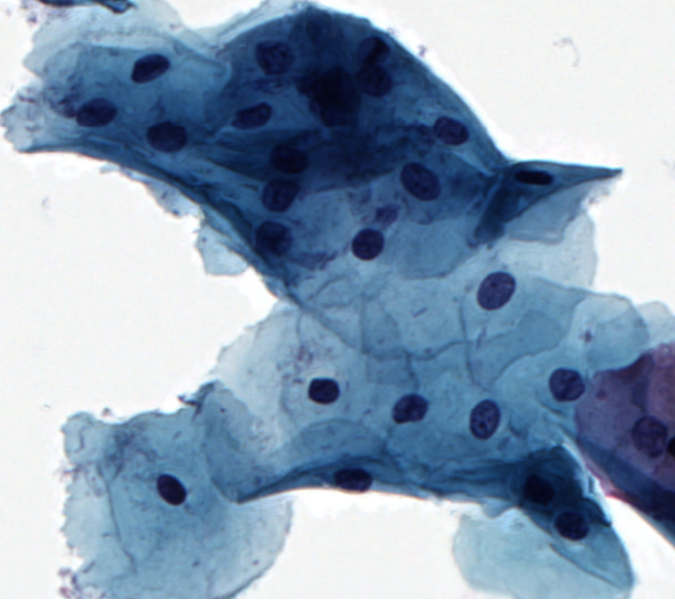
Cervical Pap test under the microscope.
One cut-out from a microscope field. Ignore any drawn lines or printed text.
Intermediate squamous cell(s).